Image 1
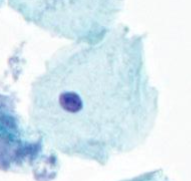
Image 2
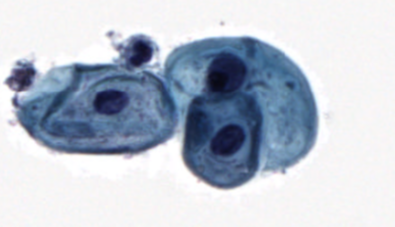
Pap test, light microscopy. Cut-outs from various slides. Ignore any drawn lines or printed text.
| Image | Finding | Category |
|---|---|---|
| 1 | superficial squamous cell(s) | normal cellular component |
| 2 | atypical squamous cells of undetermined significance (ASC-US) | epithelial cell abnormality, squamous |